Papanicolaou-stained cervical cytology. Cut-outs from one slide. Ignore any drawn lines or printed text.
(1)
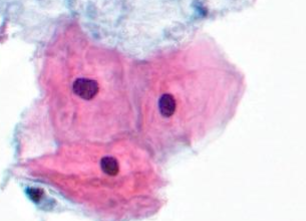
Finding: superficial squamous cell(s)
Category: normal cellular component
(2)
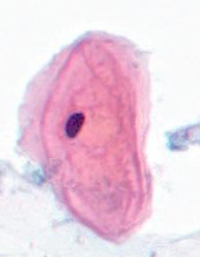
Finding: superficial squamous cell(s)
Category: normal cellular component